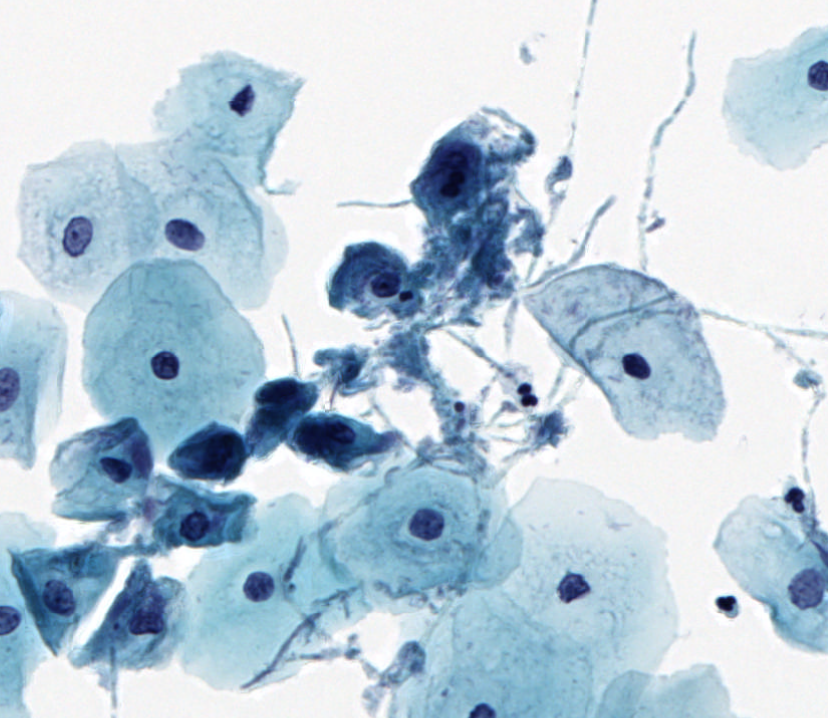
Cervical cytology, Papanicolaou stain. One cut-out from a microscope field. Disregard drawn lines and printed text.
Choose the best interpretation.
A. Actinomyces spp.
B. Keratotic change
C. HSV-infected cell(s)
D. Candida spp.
D. Candida spp.